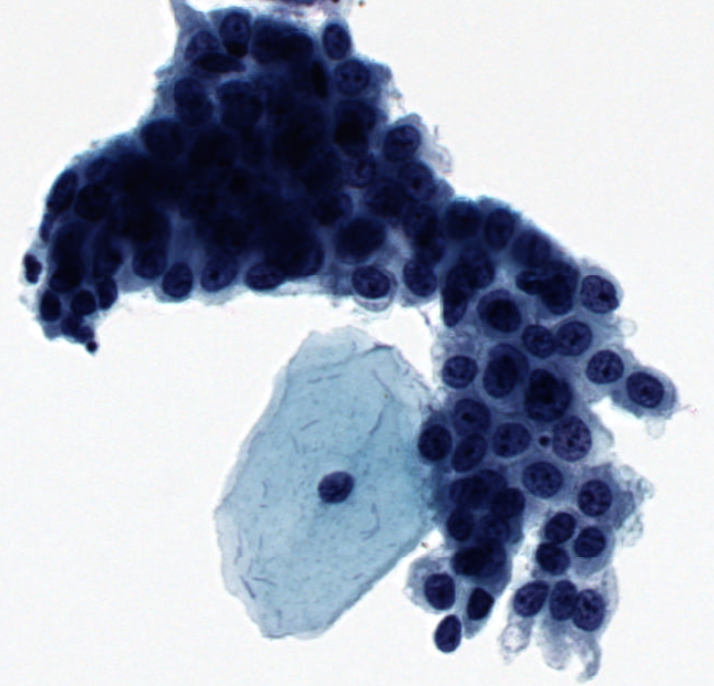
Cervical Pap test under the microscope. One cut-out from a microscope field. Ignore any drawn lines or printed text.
The finding here is parabasal cell(s).